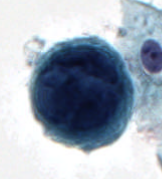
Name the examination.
Cervical cytology, Papanicolaou stain.
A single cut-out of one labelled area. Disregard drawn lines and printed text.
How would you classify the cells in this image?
Read as cell(s) infected with herpes simplex virus (HSV).